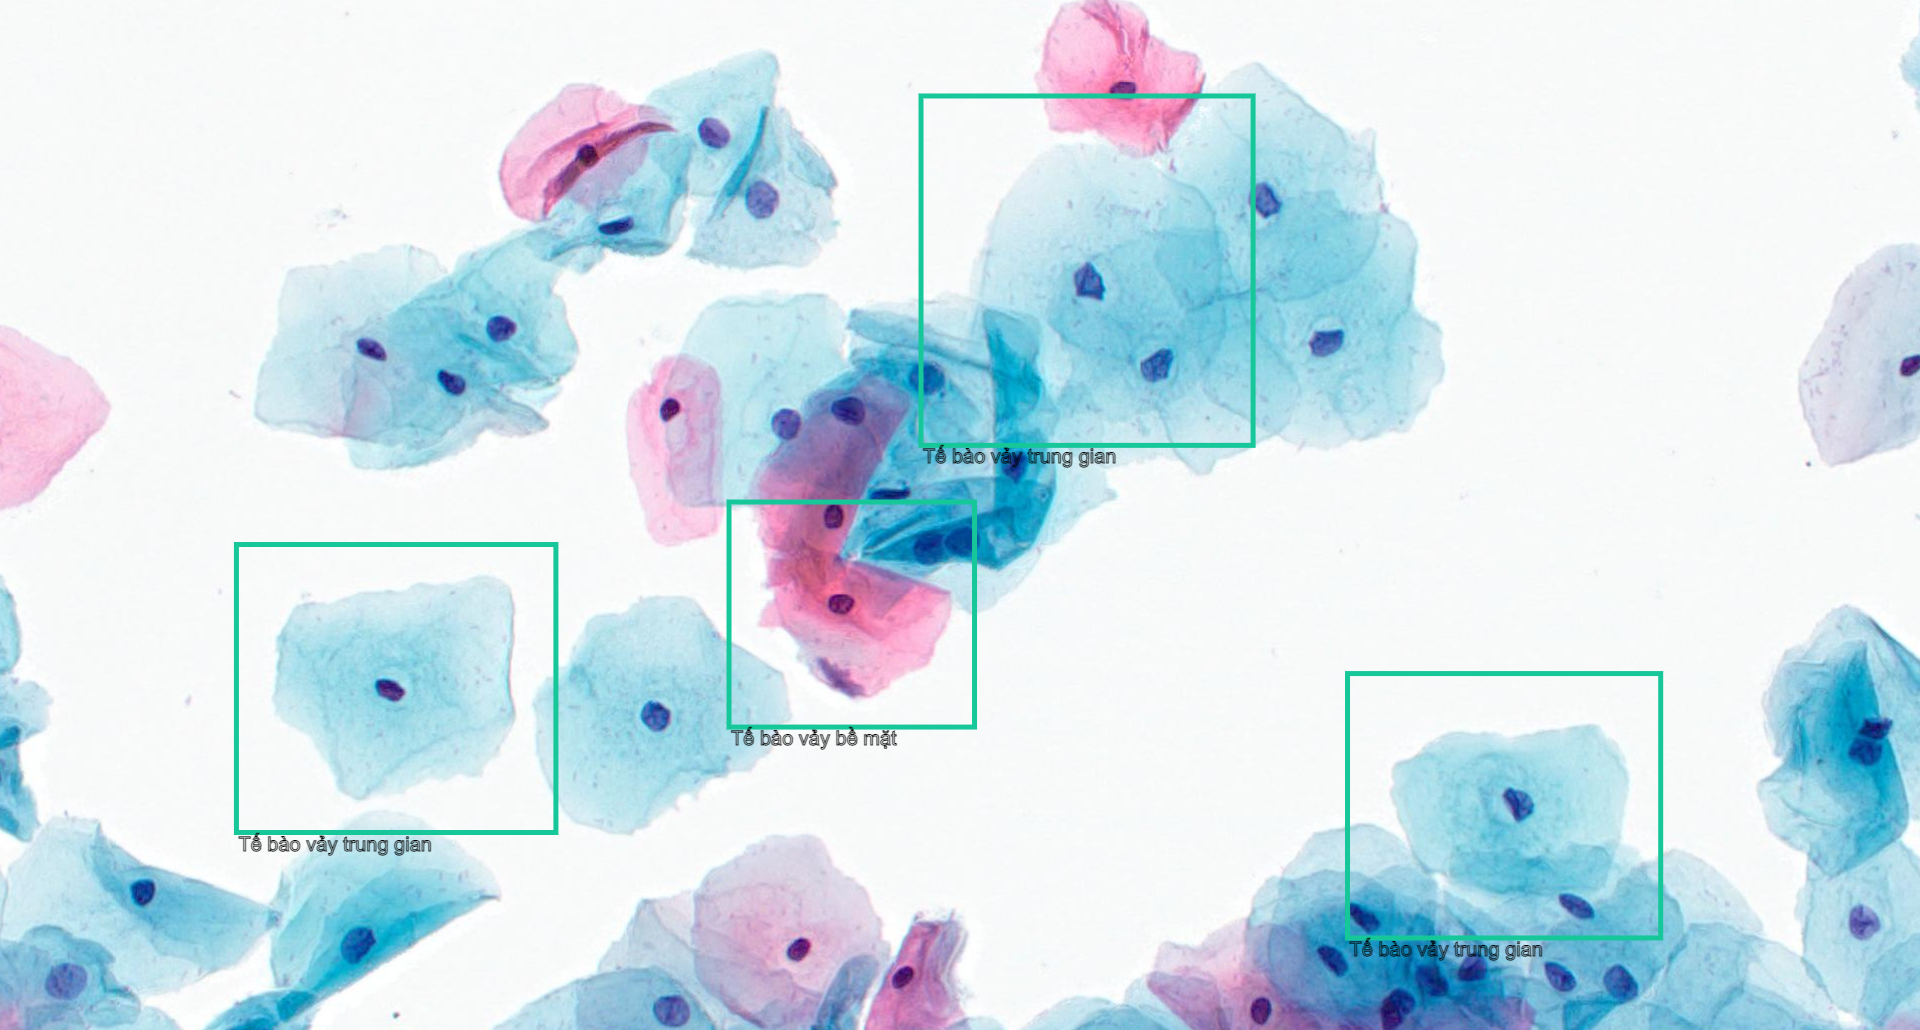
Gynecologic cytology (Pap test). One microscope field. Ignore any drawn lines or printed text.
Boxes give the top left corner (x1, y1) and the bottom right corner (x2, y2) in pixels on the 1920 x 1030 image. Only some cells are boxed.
1. Superficial squamous cell(s): x1=203, y1=537, x2=546, y2=837
2. Intermediate squamous cell(s): x1=480, y1=548, x2=827, y2=897
3. Superficial squamous cell(s): x1=559, y1=321, x2=762, y2=595
4. Intermediate squamous cell(s): x1=614, y1=19, x2=820, y2=236
5. Superficial squamous cell(s): x1=721, y1=364, x2=1000, y2=725
6. Superficial squamous cell(s): x1=729, y1=502, x2=975, y2=727
7. Intermediate squamous cell(s): x1=962, y1=109, x2=1247, y2=422
8. Intermediate squamous cell(s): x1=1346, y1=669, x2=1684, y2=943